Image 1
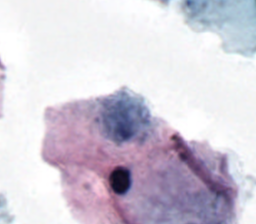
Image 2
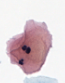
Cervical Pap test under the microscope.
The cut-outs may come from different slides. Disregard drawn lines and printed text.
{"image_1": "Trichomonas vaginalis", "image_2": "superficial squamous cell(s)"}